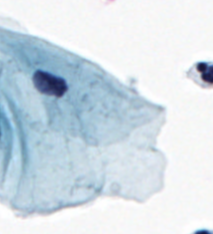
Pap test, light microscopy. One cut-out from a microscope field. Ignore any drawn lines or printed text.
Interpretation: intermediate squamous cell(s).